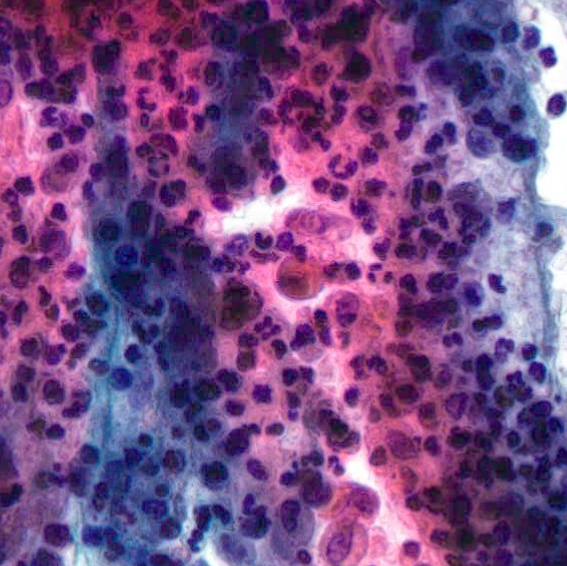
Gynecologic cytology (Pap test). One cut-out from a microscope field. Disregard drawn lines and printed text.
{"finding": "squamous cell carcinoma", "category": "epithelial cell abnormality, squamous"}